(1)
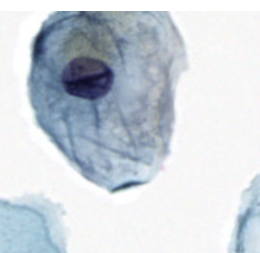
Papanicolaou-stained cervical cytology.
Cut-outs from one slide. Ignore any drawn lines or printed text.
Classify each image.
Seen here: intermediate squamous cell(s) (category: normal cellular component).
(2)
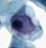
Interpretation: low-grade squamous intraepithelial lesion (LSIL).
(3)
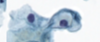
Seen here: low-grade squamous intraepithelial lesion (LSIL) (category: epithelial cell abnormality, squamous).
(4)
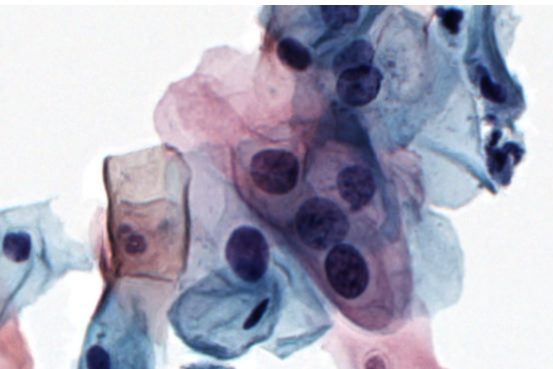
Seen here: low-grade squamous intraepithelial lesion (LSIL) (category: epithelial cell abnormality, squamous).
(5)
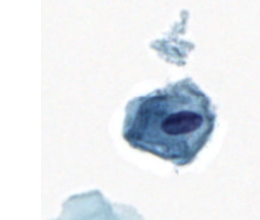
Read as squamous metaplasia.
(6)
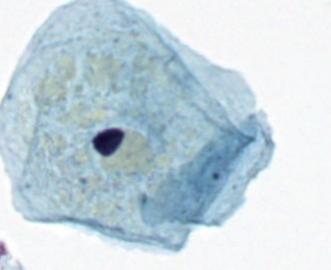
Superficial squamous cell(s). Category: normal cellular component.